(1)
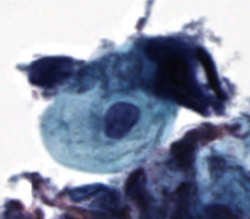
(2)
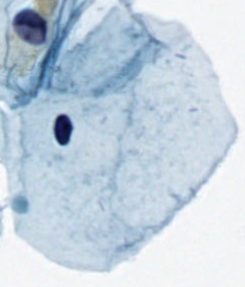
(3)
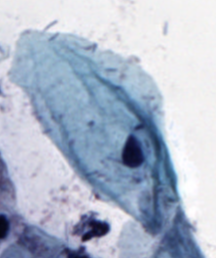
Cervical Pap test under the microscope.
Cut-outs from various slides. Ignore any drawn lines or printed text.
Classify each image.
Image 1: squamous metaplasia
Image 2: superficial squamous cell(s)
Image 3: intermediate squamous cell(s)